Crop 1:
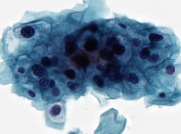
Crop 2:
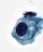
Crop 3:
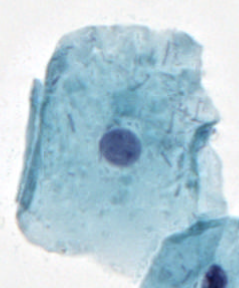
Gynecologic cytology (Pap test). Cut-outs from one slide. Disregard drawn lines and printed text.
Crop 1: low-grade squamous intraepithelial lesion (LSIL)
Crop 2: low-grade squamous intraepithelial lesion (LSIL)
Crop 3: intermediate squamous cell(s)